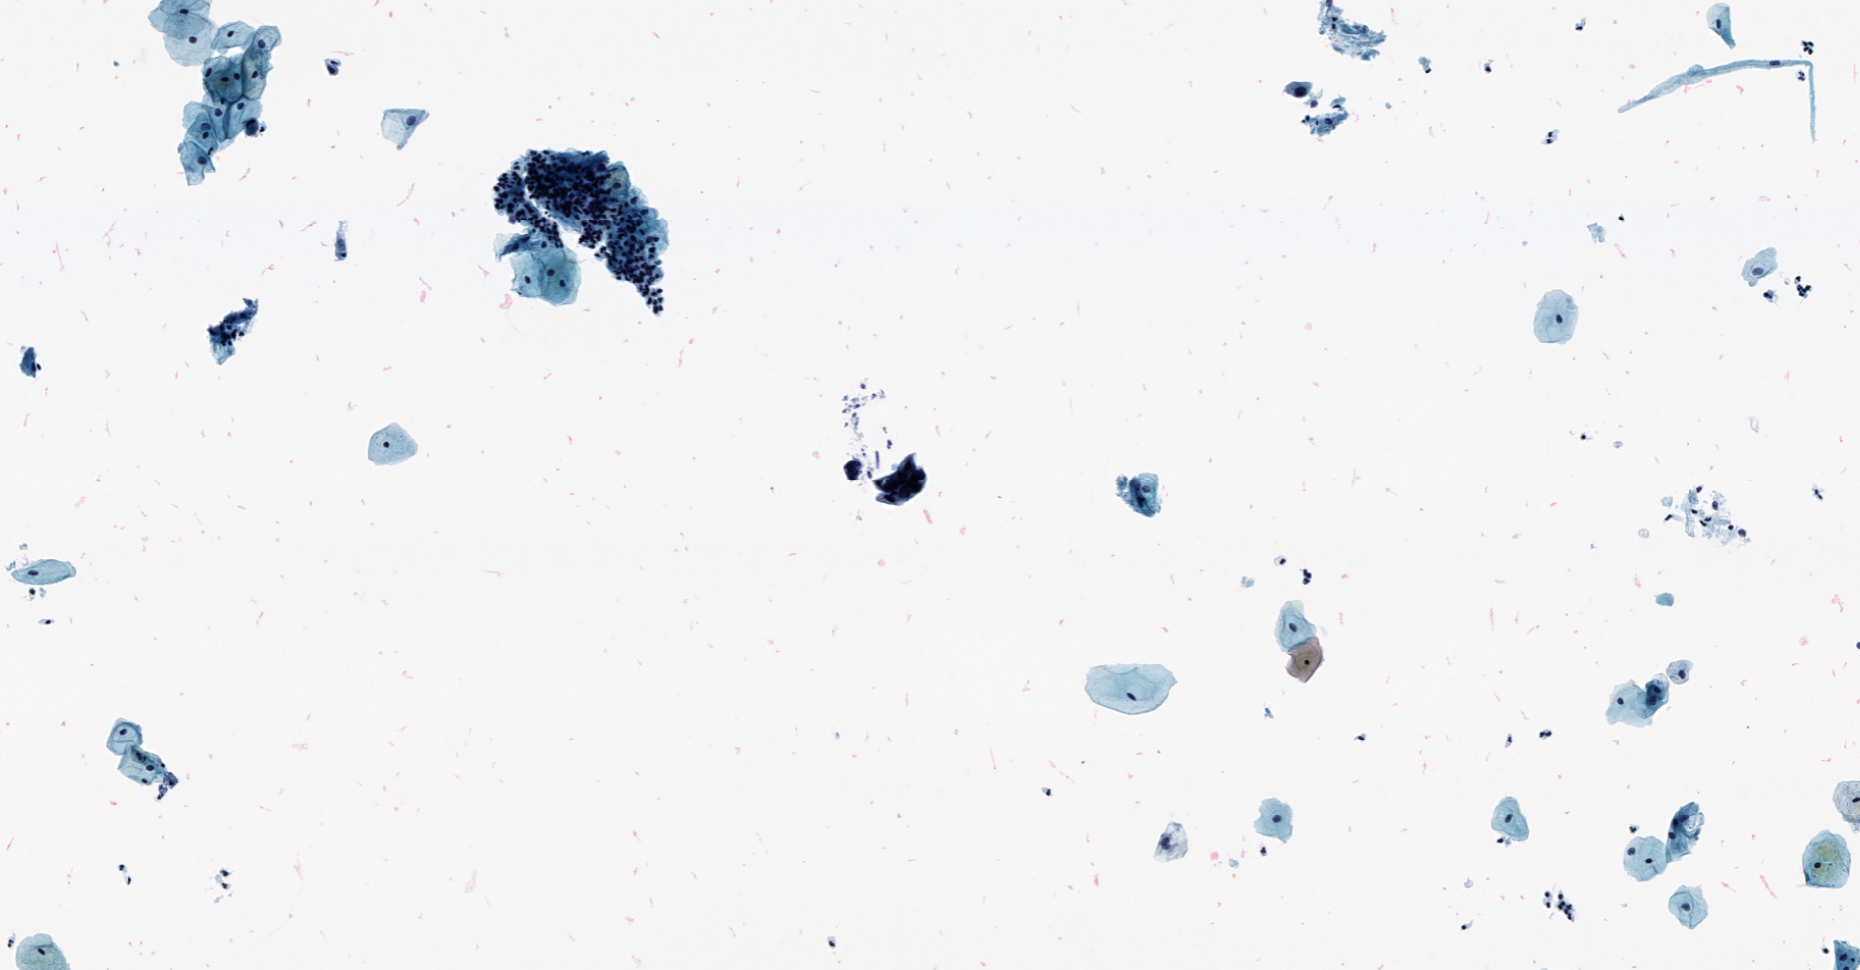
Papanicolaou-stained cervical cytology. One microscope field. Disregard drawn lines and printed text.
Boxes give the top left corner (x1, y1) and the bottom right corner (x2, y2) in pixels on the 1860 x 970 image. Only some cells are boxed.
- x1=822, y1=392, x2=968, y2=534: HSIL